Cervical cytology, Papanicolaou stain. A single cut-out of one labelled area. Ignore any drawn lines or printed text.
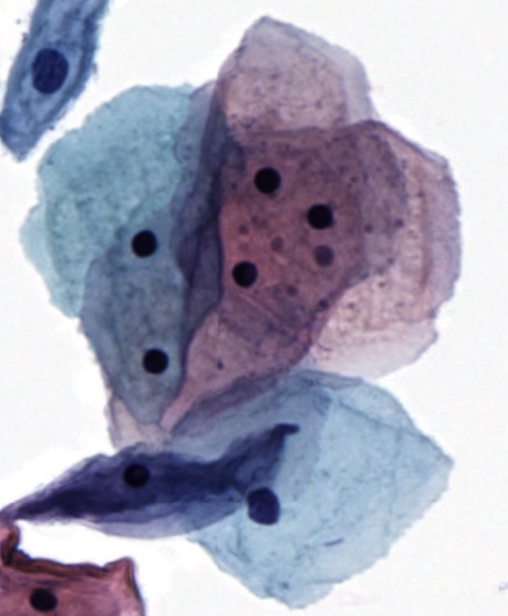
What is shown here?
Interpretation: superficial squamous cell(s).